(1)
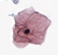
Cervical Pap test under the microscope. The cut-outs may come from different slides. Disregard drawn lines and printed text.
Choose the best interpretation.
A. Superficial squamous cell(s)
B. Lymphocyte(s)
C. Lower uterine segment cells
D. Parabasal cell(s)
A. Superficial squamous cell(s)
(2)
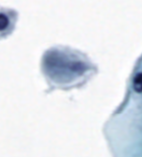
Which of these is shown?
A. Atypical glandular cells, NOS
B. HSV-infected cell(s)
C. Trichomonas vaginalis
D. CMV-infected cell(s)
C. Trichomonas vaginalis